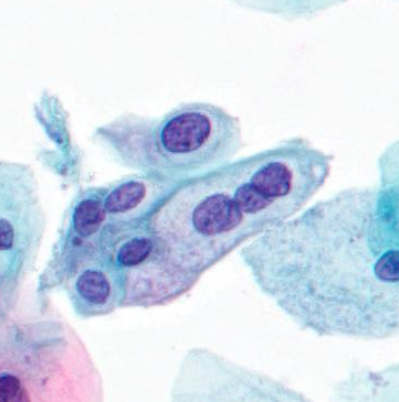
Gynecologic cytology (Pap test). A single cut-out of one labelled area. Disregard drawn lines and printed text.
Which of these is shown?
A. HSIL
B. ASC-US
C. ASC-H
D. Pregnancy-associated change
C. ASC-H